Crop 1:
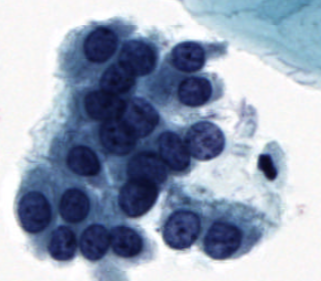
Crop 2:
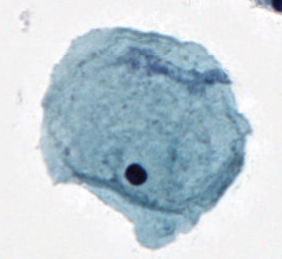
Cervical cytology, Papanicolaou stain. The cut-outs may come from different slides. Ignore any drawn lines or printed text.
Crop 1: squamous metaplasia
Crop 2: superficial squamous cell(s)